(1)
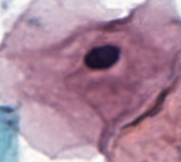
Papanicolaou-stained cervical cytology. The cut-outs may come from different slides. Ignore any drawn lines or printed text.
Finding: superficial squamous cell(s)
Category: normal cellular component
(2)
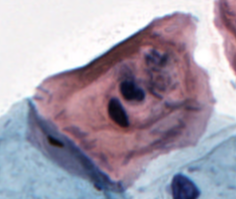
Finding: superficial squamous cell(s)
Category: normal cellular component
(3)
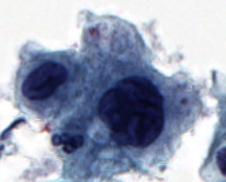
Finding: high-grade squamous intraepithelial lesion (HSIL)
Category: epithelial cell abnormality, squamous
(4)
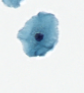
Finding: intermediate squamous cell(s)
Category: normal cellular component